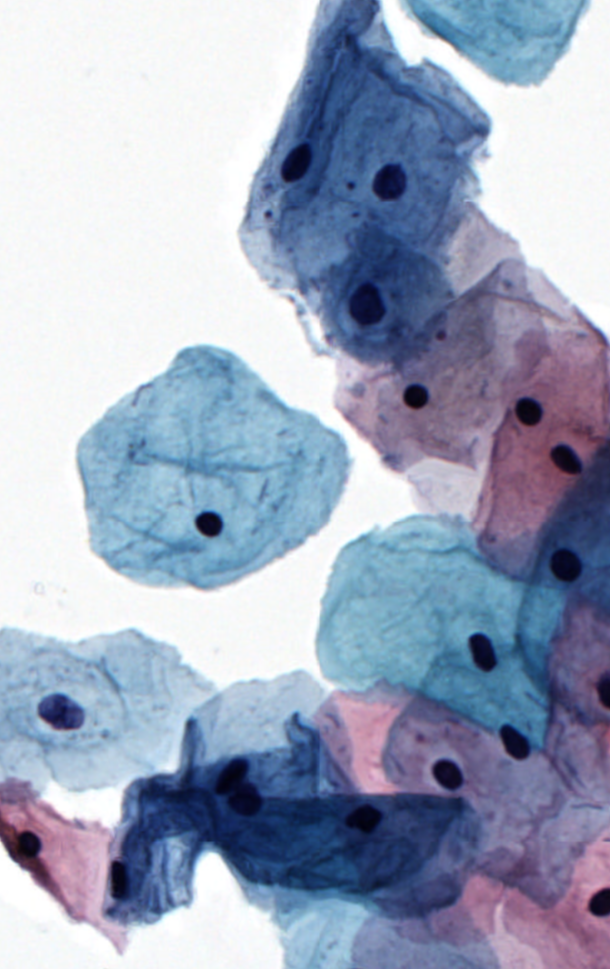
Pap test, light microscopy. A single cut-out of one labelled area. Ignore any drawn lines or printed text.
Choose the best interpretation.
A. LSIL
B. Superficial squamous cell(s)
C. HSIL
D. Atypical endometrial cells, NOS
B. Superficial squamous cell(s)